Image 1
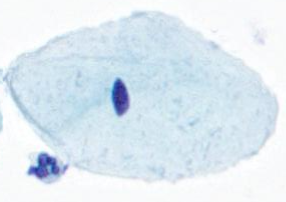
Pap test, light microscopy.
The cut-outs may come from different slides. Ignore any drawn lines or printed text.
Superficial squamous cell(s). Category: normal cellular component.
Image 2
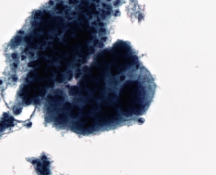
The finding here is adenocarcinoma, not otherwise specified.
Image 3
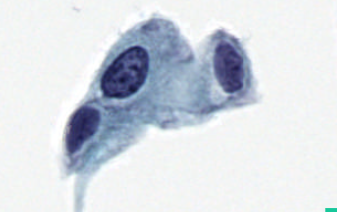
This shows ASC-H.
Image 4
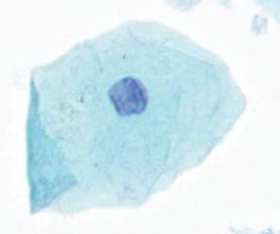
Intermediate squamous cell(s). Category: normal cellular component.